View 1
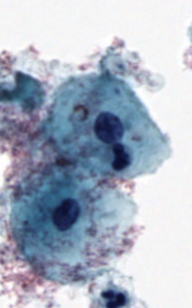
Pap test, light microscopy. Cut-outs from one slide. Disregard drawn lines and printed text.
Intermediate squamous cell(s). Category: normal cellular component.
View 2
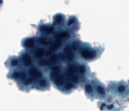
Parabasal cell(s). Category: normal cellular component.
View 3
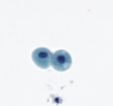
This shows parabasal cell(s).